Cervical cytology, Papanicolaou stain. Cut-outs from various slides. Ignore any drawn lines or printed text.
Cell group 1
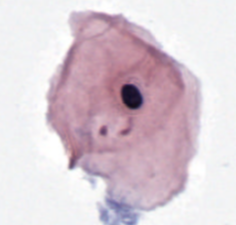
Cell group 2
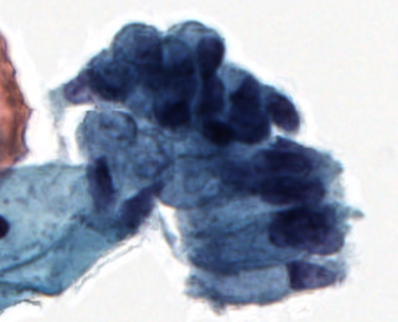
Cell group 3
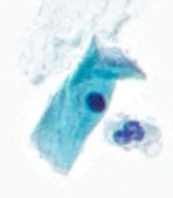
Cell group 1: superficial squamous cell(s)
Cell group 2: endocervical cell(s)
Cell group 3: superficial squamous cell(s)